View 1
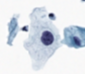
Gynecologic cytology (Pap test).
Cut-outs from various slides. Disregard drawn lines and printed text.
This shows low-grade squamous intraepithelial lesion (LSIL).
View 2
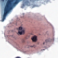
Superficial squamous cell(s).
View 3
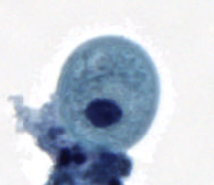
Seen here: intermediate squamous cell(s) (category: normal cellular component).
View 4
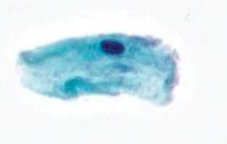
This shows superficial squamous cell(s).
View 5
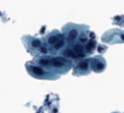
This shows squamous metaplasia.
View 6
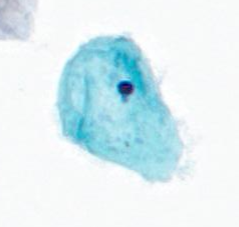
Read as superficial squamous cell(s).